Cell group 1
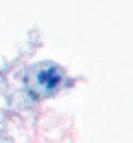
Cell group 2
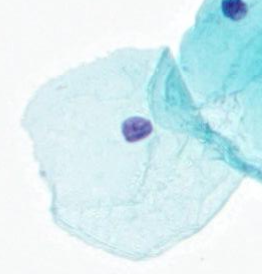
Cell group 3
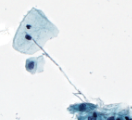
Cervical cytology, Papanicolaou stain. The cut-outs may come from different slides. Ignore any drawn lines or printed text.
Cell group 1: polymorphonuclear neutrophil(s)
Cell group 2: intermediate squamous cell(s)
Cell group 3: fungal organisms morphologically consistent with Candida spp.